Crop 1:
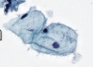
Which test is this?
Papanicolaou-stained cervical cytology.
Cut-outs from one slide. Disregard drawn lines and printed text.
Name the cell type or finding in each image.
Intermediate squamous cell(s). Category: normal cellular component.
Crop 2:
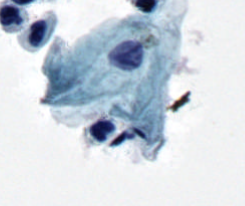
Seen here: intermediate squamous cell(s) (category: normal cellular component).
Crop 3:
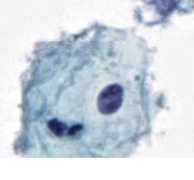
Interpretation: intermediate squamous cell(s).
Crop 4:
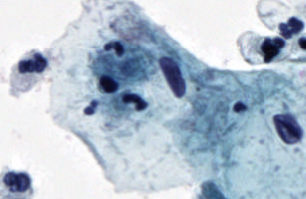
Intermediate squamous cell(s).
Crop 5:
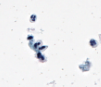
Interpretation: neutrophil(s).
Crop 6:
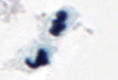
Interpretation: neutrophil(s).
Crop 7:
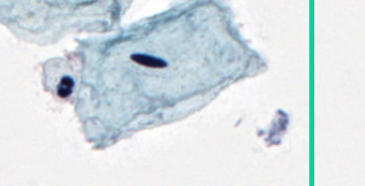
Superficial squamous cell(s). Category: normal cellular component.
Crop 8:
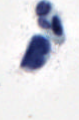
Read as neutrophil(s).